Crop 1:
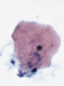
Cervical Pap test under the microscope.
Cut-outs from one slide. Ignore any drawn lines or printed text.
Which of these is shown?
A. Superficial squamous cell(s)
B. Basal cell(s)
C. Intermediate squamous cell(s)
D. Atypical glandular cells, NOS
A. Superficial squamous cell(s)
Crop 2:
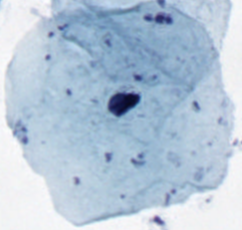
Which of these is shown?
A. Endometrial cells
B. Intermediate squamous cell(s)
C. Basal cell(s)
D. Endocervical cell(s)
B. Intermediate squamous cell(s)